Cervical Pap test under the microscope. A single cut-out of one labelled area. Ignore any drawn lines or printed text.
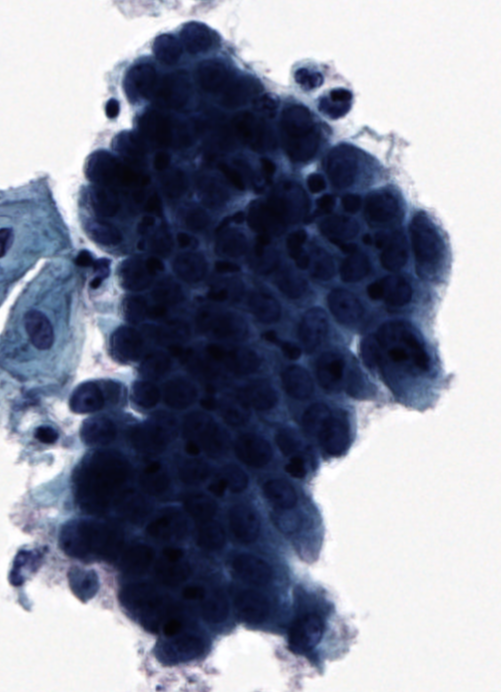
Interpretation: endocervical glandular cell(s).